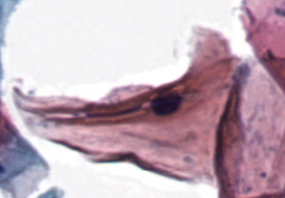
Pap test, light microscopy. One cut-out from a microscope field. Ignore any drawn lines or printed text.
{"finding": "superficial squamous cell(s)", "category": "normal cellular component"}